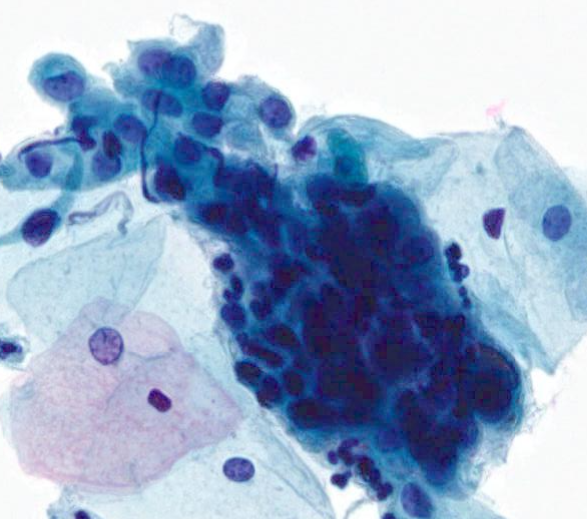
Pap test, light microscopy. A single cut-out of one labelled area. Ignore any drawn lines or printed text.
{"finding": "endocervical cell(s)", "category": "normal cellular component"}